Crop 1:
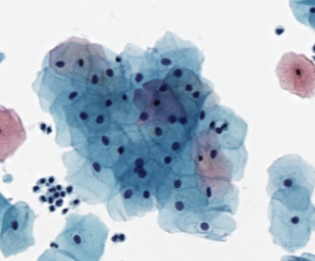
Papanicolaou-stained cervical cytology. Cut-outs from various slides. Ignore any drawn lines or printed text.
{"finding": "intermediate squamous cell(s)", "category": "normal cellular component"}
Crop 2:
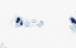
{"finding": "neutrophil(s)"}
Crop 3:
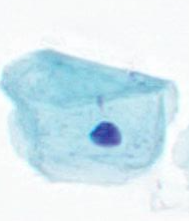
{"finding": "intermediate squamous cell(s)", "category": "normal cellular component"}
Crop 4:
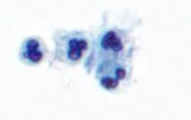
{"finding": "neutrophil(s)"}
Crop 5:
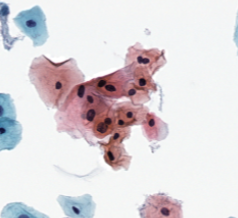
{"finding": "LSIL", "category": "epithelial cell abnormality, squamous"}